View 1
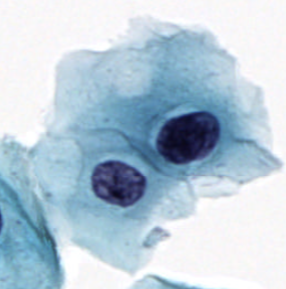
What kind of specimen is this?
Cervical Pap test under the microscope.
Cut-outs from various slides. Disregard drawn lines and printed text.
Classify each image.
Interpretation: ASC-US.
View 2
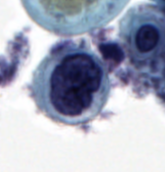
Seen here: high-grade squamous intraepithelial lesion (HSIL) (category: epithelial cell abnormality, squamous).
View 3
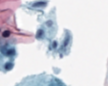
This shows fungal organisms morphologically consistent with Candida spp.
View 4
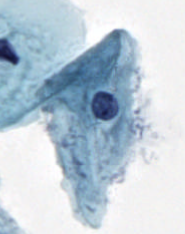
The finding here is intermediate squamous cell(s).
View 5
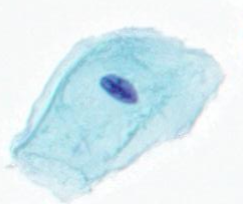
Seen here: intermediate squamous cell(s) (category: normal cellular component).